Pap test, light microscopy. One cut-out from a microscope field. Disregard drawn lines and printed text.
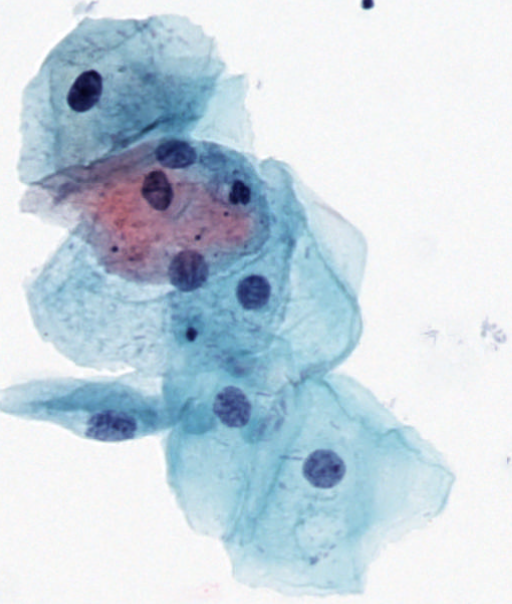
Intermediate squamous cell(s).